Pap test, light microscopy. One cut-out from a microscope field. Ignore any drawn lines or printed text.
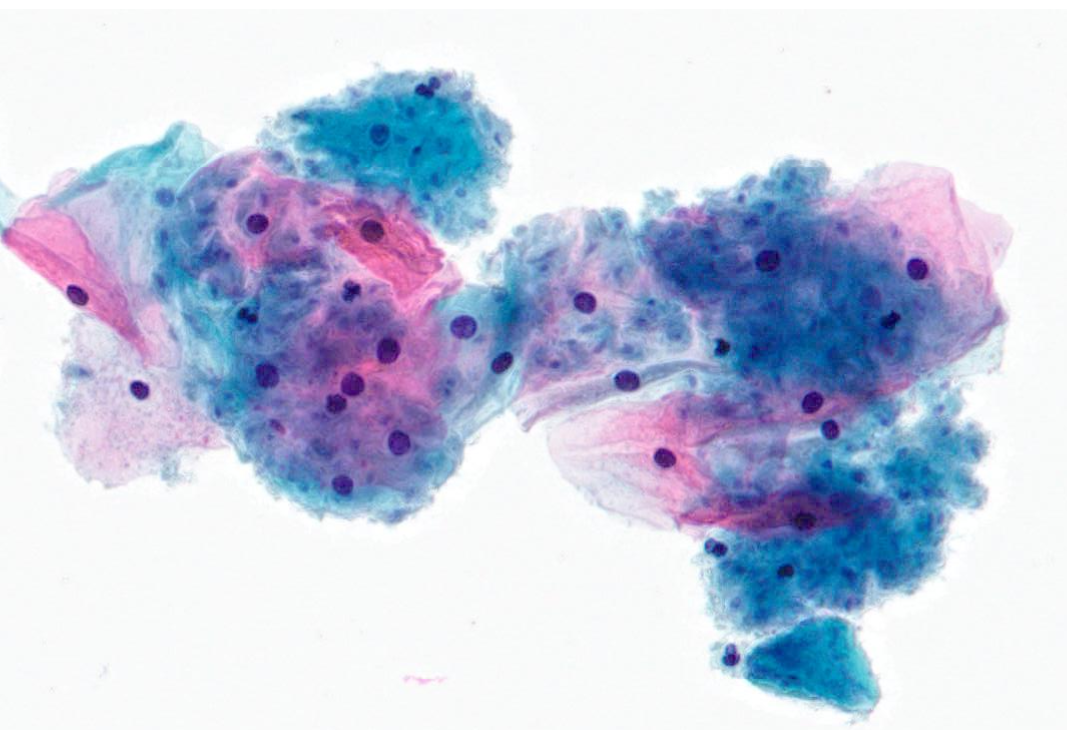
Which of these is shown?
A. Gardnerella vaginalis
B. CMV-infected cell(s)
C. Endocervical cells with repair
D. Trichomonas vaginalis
D. Trichomonas vaginalis